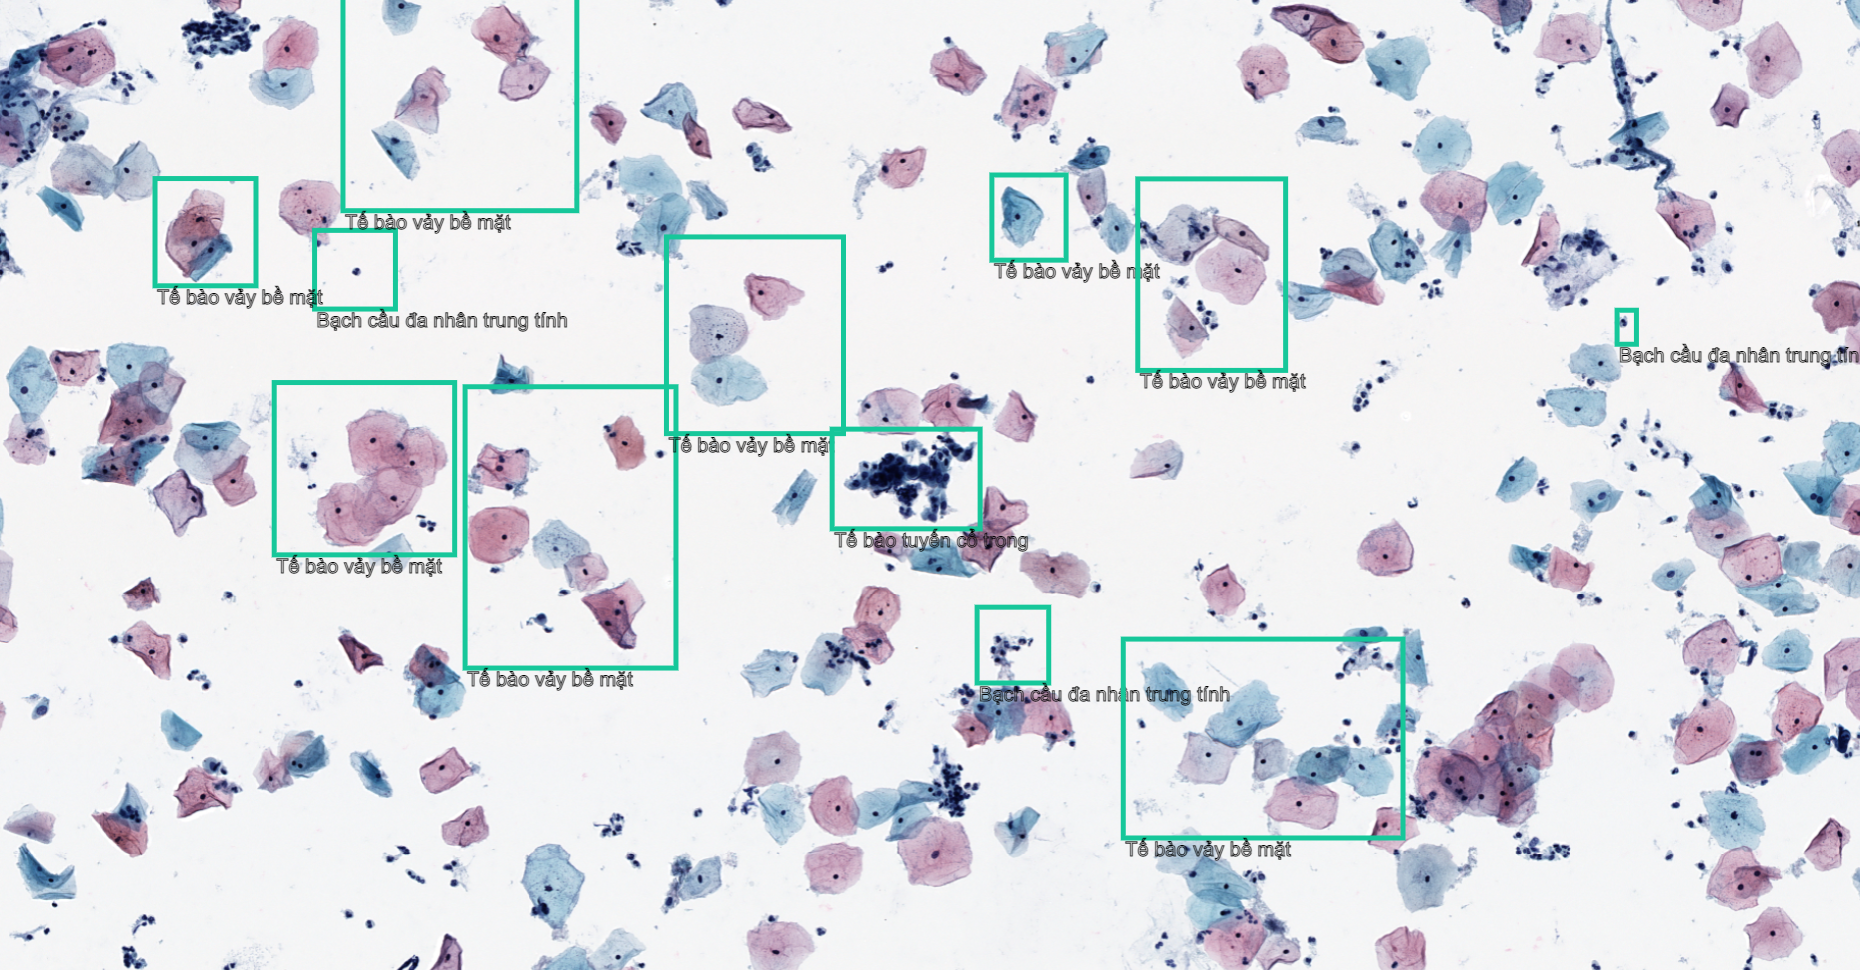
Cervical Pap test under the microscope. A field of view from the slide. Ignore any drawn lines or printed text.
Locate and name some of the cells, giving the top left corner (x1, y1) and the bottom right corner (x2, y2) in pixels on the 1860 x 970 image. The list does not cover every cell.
Superficial squamous cell(s) at x1=155, y1=179, x2=256, y2=286
Superficial squamous cell(s) at x1=274, y1=383, x2=455, y2=555
Neutrophil(s) at x1=315, y1=230, x2=395, y2=309
Superficial squamous cell(s) at x1=343, y1=0, x2=577, y2=211
Superficial squamous cell(s) at x1=465, y1=387, x2=676, y2=668
Neutrophil(s) at x1=592, y1=796, x2=663, y2=886
Superficial squamous cell(s) at x1=666, y1=237, x2=843, y2=434
Neutrophil(s) at x1=671, y1=755, x2=732, y2=836
Superficial squamous cell(s) at x1=723, y1=709, x2=900, y2=917
Endocervical glandular cell(s) at x1=832, y1=429, x2=980, y2=529
Superficial squamous cell(s) at x1=927, y1=0, x2=1119, y2=143
Neutrophil(s) at x1=977, y1=607, x2=1049, y2=683
Superficial squamous cell(s) at x1=992, y1=175, x2=1066, y2=260
Superficial squamous cell(s) at x1=1121, y1=407, x2=1254, y2=519
Superficial squamous cell(s) at x1=1123, y1=639, x2=1403, y2=838
Superficial squamous cell(s) at x1=1138, y1=179, x2=1286, y2=370
Neutrophil(s) at x1=1339, y1=346, x2=1407, y2=415
Superficial squamous cell(s) at x1=1405, y1=104, x2=1547, y2=261
Superficial squamous cell(s) at x1=1423, y1=637, x2=1626, y2=834